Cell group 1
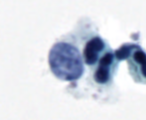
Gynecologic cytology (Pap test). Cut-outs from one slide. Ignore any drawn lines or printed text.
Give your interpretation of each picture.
The finding here is histiocyte(s).
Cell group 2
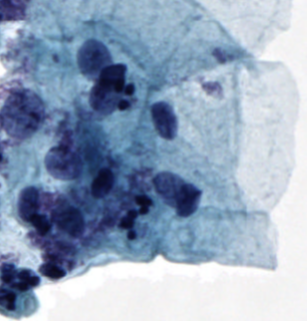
Interpretation: intermediate squamous cell(s).
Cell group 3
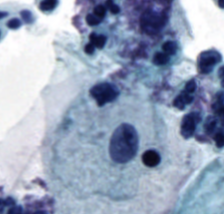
Interpretation: intermediate squamous cell(s).